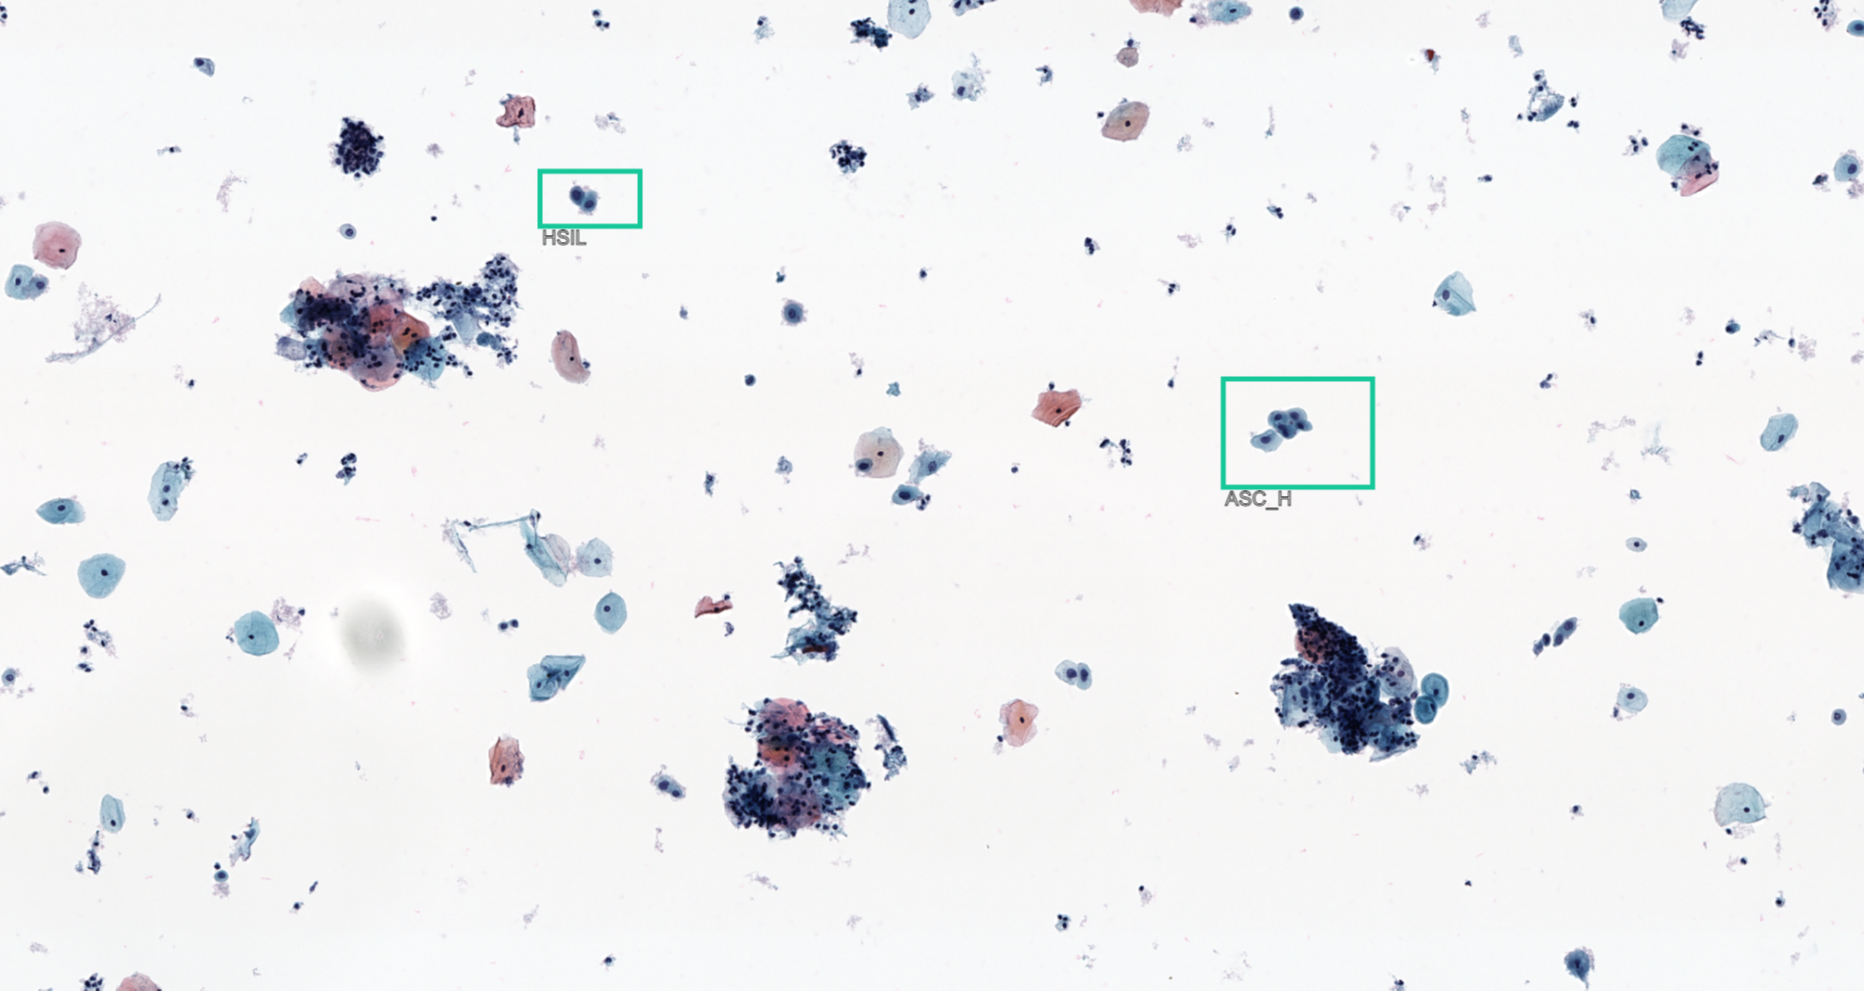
Papanicolaou-stained cervical cytology.
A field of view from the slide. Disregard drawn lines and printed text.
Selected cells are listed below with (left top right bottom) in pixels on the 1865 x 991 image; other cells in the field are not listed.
1. High-grade squamous intraepithelial lesion (HSIL): (541 172 641 227)
2. ASC-H: (788 423 1053 559)
3. Low-grade squamous intraepithelial lesion (LSIL): (1044 642 1142 707)
4. ASC-H: (1224 379 1373 488)
5. ASC-H: (1526 613 1591 662)